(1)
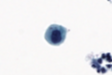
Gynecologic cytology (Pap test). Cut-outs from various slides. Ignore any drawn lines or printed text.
Read as low-grade squamous intraepithelial lesion (LSIL).
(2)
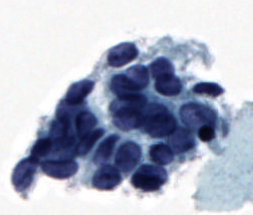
HSIL.